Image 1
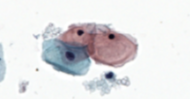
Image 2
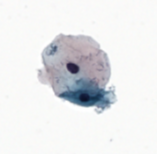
Cervical cytology, Papanicolaou stain.
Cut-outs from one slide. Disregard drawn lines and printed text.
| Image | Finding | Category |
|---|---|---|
| 1 | superficial squamous cell(s) | normal cellular component |
| 2 | superficial squamous cell(s) | normal cellular component |